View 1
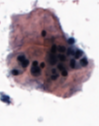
Gynecologic cytology (Pap test).
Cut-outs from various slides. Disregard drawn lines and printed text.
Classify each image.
Gardnerella vaginalis. Category: organism.
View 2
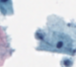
Trichomonas vaginalis.
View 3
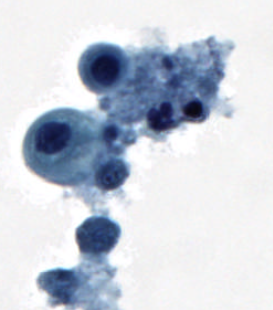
This shows parabasal cell(s).
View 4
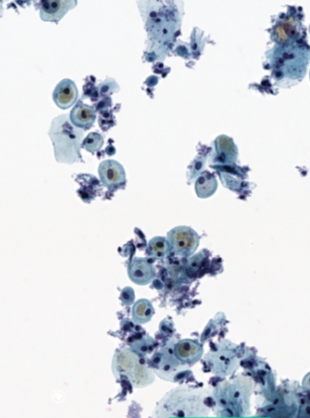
This shows parabasal cell(s).
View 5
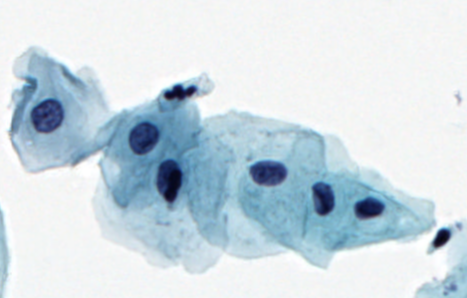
Intermediate squamous cell(s).